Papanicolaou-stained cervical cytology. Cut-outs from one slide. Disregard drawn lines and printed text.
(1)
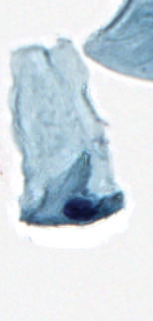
Finding: intermediate squamous cell(s)
Category: normal cellular component
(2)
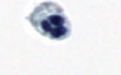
Finding: polymorphonuclear neutrophil(s)
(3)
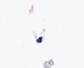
Finding: polymorphonuclear neutrophil(s)
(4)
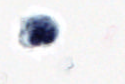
Finding: polymorphonuclear neutrophil(s)